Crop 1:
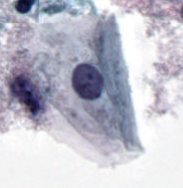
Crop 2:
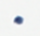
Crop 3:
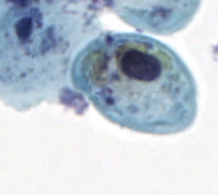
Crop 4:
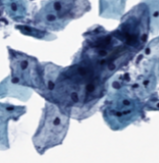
Gynecologic cytology (Pap test).
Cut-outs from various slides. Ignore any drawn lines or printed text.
Crop 1: intermediate squamous cell(s)
Crop 2: Trichomonas vaginalis
Crop 3: parabasal cell(s)
Crop 4: Gardnerella vaginalis